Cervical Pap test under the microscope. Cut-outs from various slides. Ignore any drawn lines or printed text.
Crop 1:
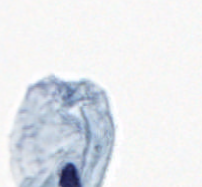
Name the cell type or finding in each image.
This shows intermediate squamous cell(s).
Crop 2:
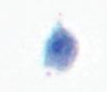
The finding here is Trichomonas vaginalis.
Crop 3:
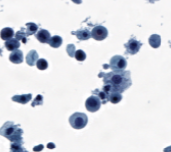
This shows parabasal cell(s).
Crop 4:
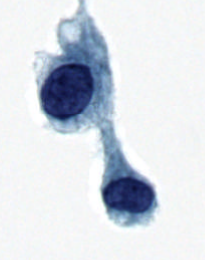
This shows squamous metaplasia.
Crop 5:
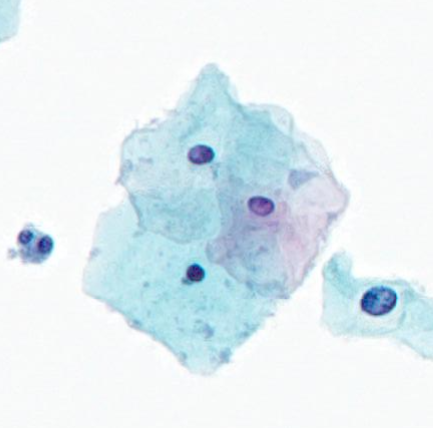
Superficial squamous cell(s).
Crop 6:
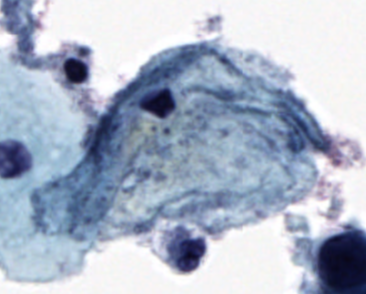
Superficial squamous cell(s). Category: normal cellular component.
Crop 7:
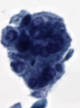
Squamous metaplasia.
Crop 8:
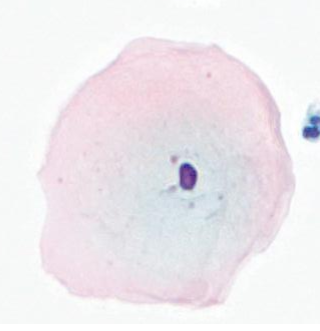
Interpretation: superficial squamous cell(s).